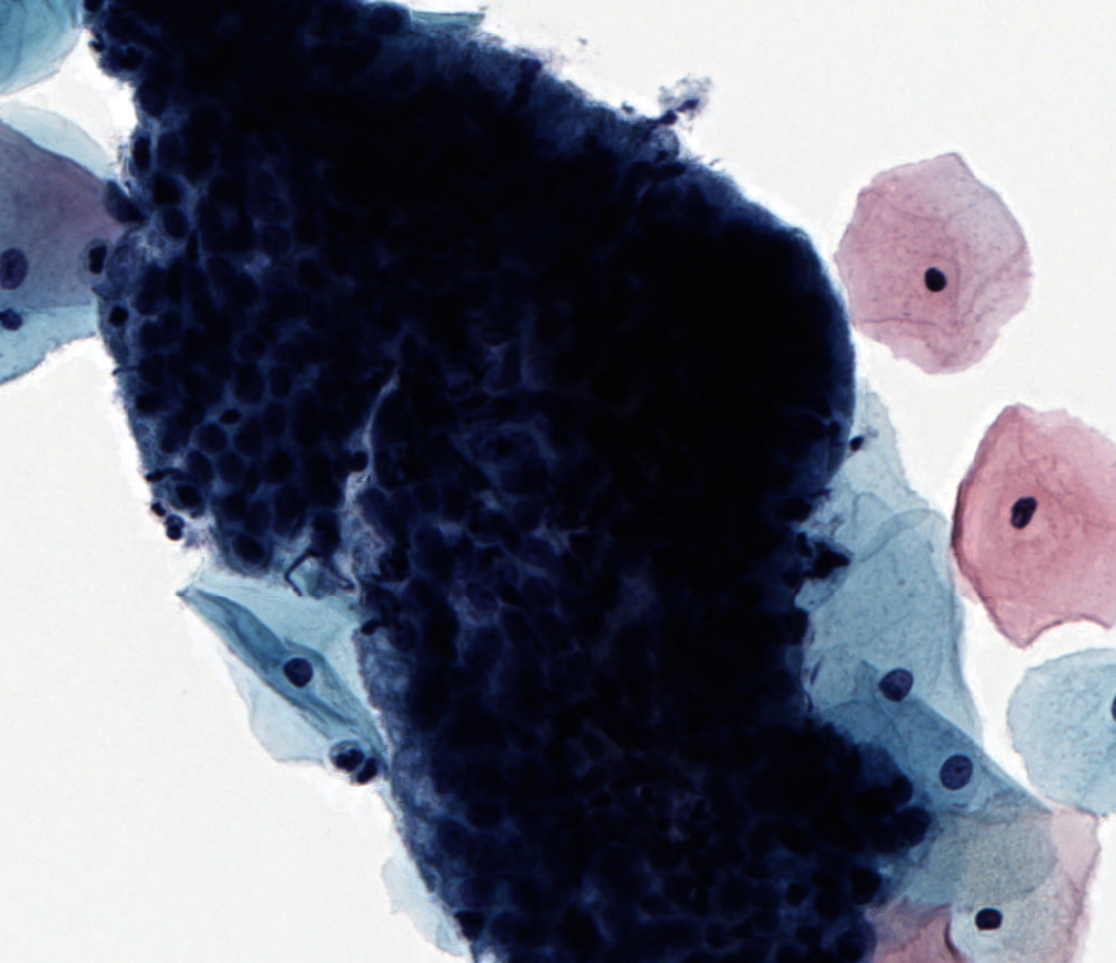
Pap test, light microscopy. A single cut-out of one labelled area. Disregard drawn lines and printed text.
Finding: endometrial cells